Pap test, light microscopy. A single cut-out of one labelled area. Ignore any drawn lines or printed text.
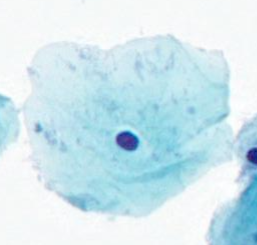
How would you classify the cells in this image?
This shows superficial squamous cell(s).